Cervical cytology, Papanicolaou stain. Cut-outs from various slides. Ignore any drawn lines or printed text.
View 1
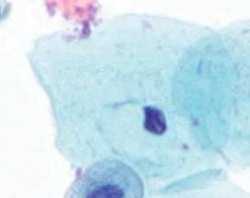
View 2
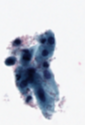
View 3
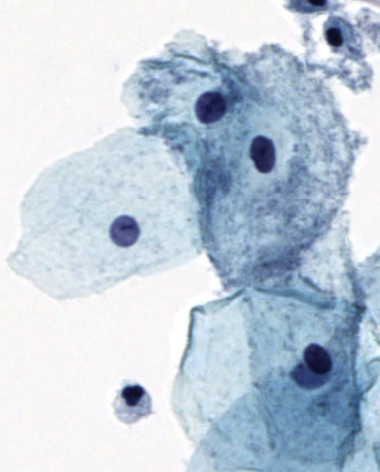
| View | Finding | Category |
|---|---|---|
| 1 | squamous metaplasia | non-neoplastic finding |
| 2 | squamous metaplasia | non-neoplastic finding |
| 3 | Gardnerella vaginalis | organism |